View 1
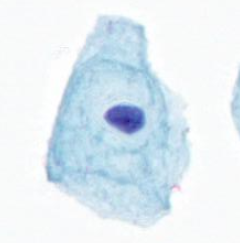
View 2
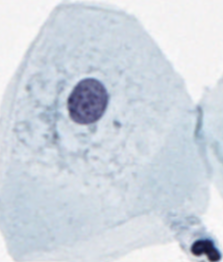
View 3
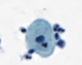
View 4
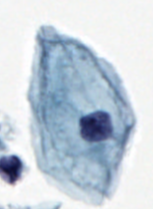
Cervical cytology, Papanicolaou stain.
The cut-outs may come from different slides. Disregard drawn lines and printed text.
View 1: intermediate squamous cell(s)
View 2: intermediate squamous cell(s)
View 3: parabasal cell(s)
View 4: intermediate squamous cell(s)